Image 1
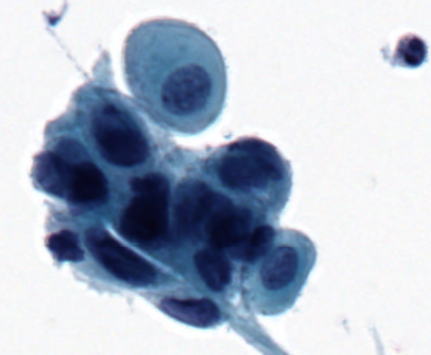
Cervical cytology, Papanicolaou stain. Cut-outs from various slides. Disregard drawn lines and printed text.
Finding: atypical squamous cells, cannot exclude HSIL (ASC-H)
Category: epithelial cell abnormality, squamous
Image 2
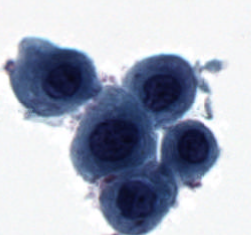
Finding: parabasal cell(s)
Category: normal cellular component
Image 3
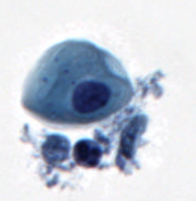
Finding: parabasal cell(s)
Category: normal cellular component
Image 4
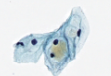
Finding: superficial squamous cell(s)
Category: normal cellular component